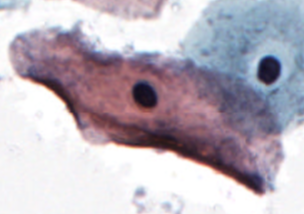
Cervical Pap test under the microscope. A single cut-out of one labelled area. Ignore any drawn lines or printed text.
Seen here: superficial squamous cell(s) (category: normal cellular component).